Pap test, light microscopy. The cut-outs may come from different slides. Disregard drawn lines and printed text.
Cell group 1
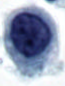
Finding: atypical squamous cells, cannot exclude HSIL (ASC-H)
Category: epithelial cell abnormality, squamous
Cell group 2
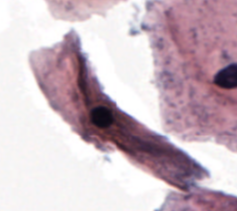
Finding: superficial squamous cell(s)
Category: normal cellular component
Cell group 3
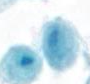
Finding: Trichomonas vaginalis
Category: organism
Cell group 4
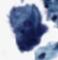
Finding: Gardnerella vaginalis (shift in flora suggestive of bacterial vaginosis)
Category: organism
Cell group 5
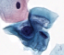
Finding: low-grade squamous intraepithelial lesion (LSIL)
Category: epithelial cell abnormality, squamous
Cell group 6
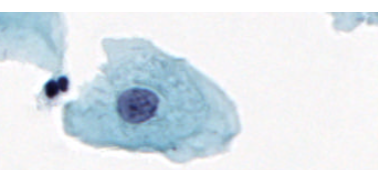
Finding: intermediate squamous cell(s)
Category: normal cellular component
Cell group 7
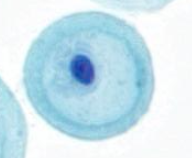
Finding: intermediate squamous cell(s)
Category: normal cellular component
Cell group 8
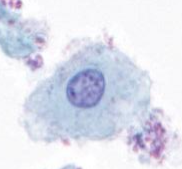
Finding: atypical squamous cells of undetermined significance (ASC-US)
Category: epithelial cell abnormality, squamous